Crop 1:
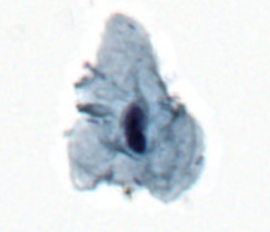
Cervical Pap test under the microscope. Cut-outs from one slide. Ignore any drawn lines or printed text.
This shows intermediate squamous cell(s).
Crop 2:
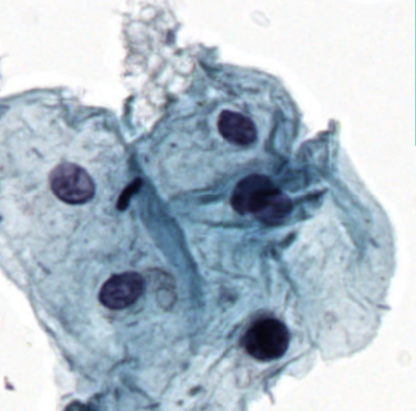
Read as intermediate squamous cell(s).
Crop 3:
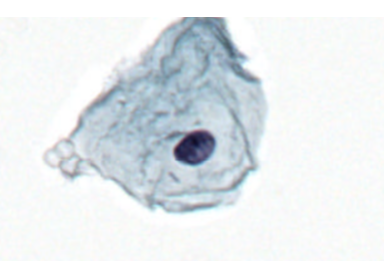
Interpretation: intermediate squamous cell(s).
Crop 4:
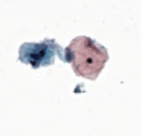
This shows superficial squamous cell(s).
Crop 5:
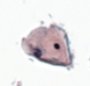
Seen here: superficial squamous cell(s) (category: normal cellular component).
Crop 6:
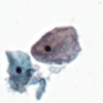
Seen here: superficial squamous cell(s) (category: normal cellular component).
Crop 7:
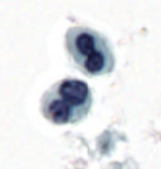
Read as polymorphonuclear neutrophil(s).
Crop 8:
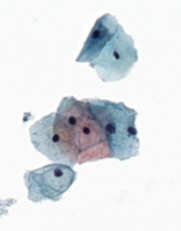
Superficial squamous cell(s). Category: normal cellular component.